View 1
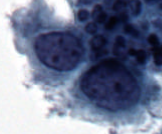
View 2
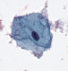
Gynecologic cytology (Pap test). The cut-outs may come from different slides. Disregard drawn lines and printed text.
View 1: high-grade squamous intraepithelial lesion (HSIL)
View 2: intermediate squamous cell(s)